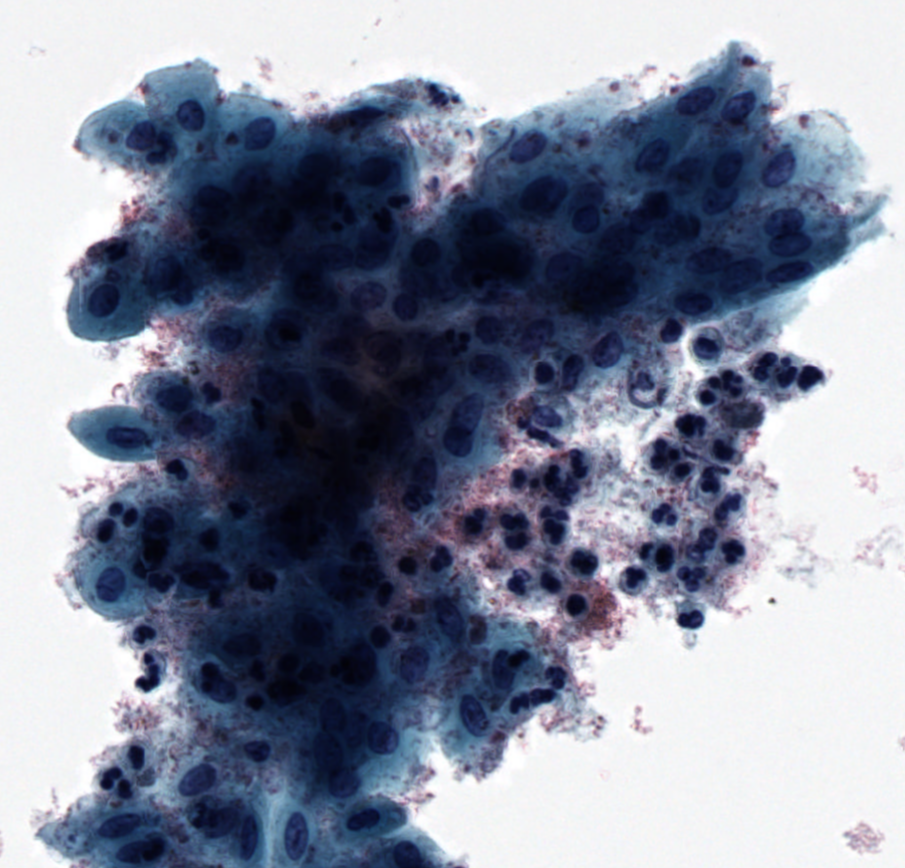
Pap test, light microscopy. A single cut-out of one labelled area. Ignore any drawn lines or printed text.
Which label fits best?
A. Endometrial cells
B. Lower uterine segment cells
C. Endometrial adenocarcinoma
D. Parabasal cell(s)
D. Parabasal cell(s)